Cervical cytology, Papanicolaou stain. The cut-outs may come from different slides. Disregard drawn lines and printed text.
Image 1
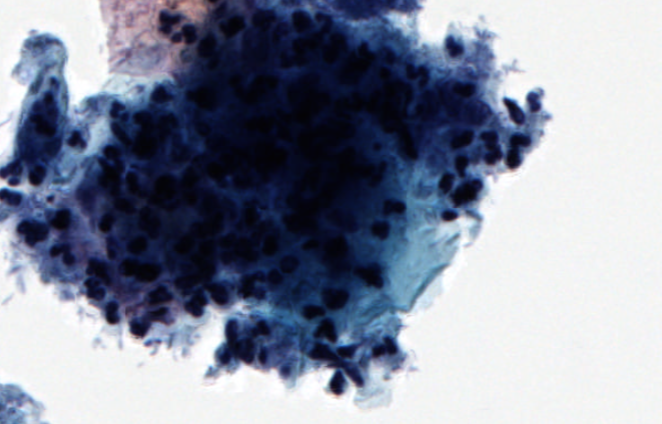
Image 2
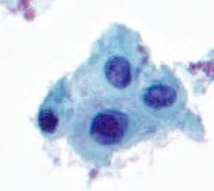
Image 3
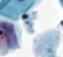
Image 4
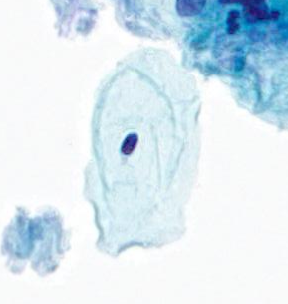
Image 1: neutrophil(s)
Image 2: parabasal cell(s)
Image 3: Trichomonas vaginalis
Image 4: superficial squamous cell(s)